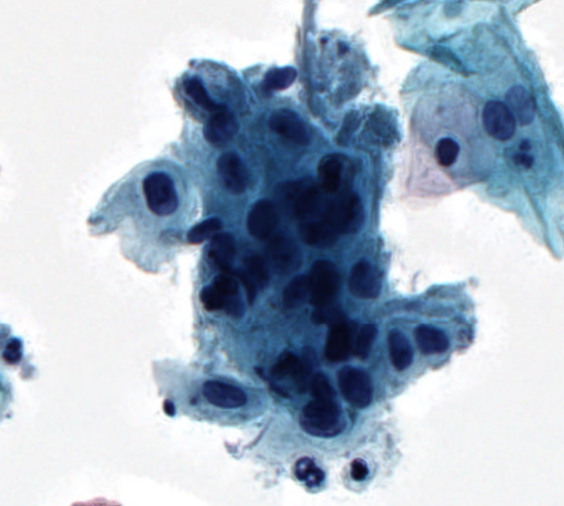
Pap test, light microscopy.
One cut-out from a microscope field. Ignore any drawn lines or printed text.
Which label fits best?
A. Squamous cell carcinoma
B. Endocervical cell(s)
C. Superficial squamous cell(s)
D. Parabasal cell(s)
D. Parabasal cell(s)